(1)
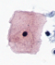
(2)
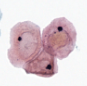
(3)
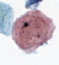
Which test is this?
Gynecologic cytology (Pap test).
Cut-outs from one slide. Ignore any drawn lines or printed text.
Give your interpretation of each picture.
Image 1: superficial squamous cell(s)
Image 2: superficial squamous cell(s)
Image 3: superficial squamous cell(s)